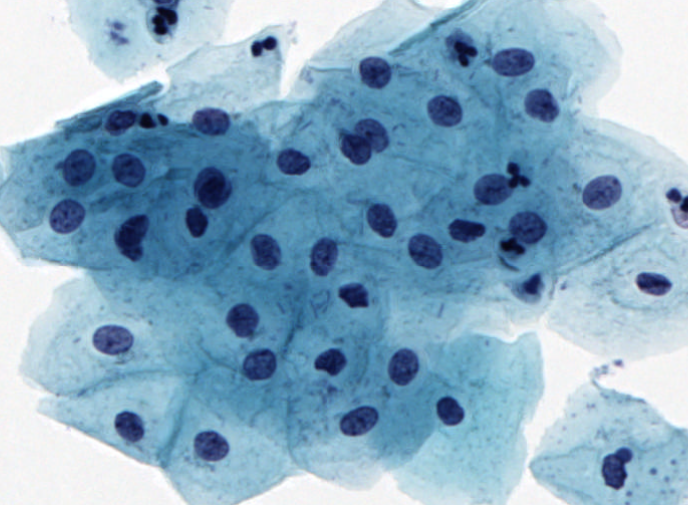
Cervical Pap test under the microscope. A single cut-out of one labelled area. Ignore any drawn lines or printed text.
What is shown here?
The finding here is intermediate squamous cell(s).